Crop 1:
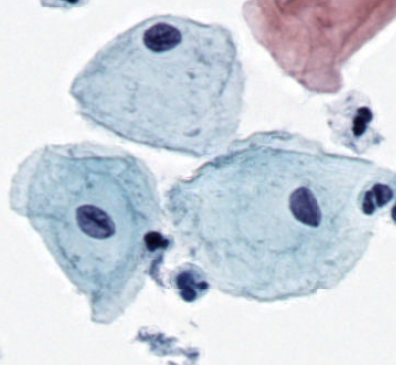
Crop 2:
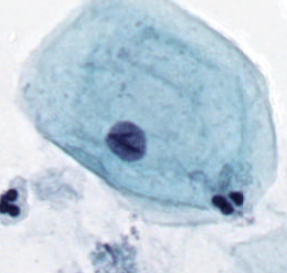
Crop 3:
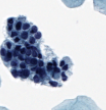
Cervical Pap test under the microscope.
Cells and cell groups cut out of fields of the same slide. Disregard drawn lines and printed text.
Crop 1: intermediate squamous cell(s)
Crop 2: intermediate squamous cell(s)
Crop 3: endocervical cell(s)